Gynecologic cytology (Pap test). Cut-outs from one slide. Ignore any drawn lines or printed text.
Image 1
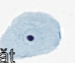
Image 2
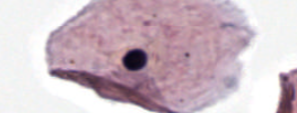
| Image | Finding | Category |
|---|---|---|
| 1 | superficial squamous cell(s) | normal cellular component |
| 2 | superficial squamous cell(s) | normal cellular component |